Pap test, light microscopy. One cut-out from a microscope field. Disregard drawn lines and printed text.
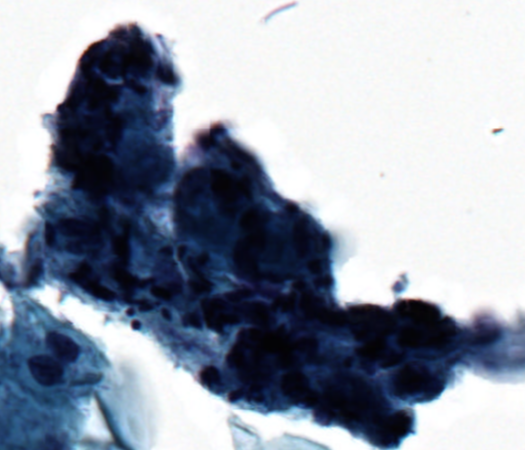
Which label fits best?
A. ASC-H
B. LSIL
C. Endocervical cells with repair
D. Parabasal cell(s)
D. Parabasal cell(s)